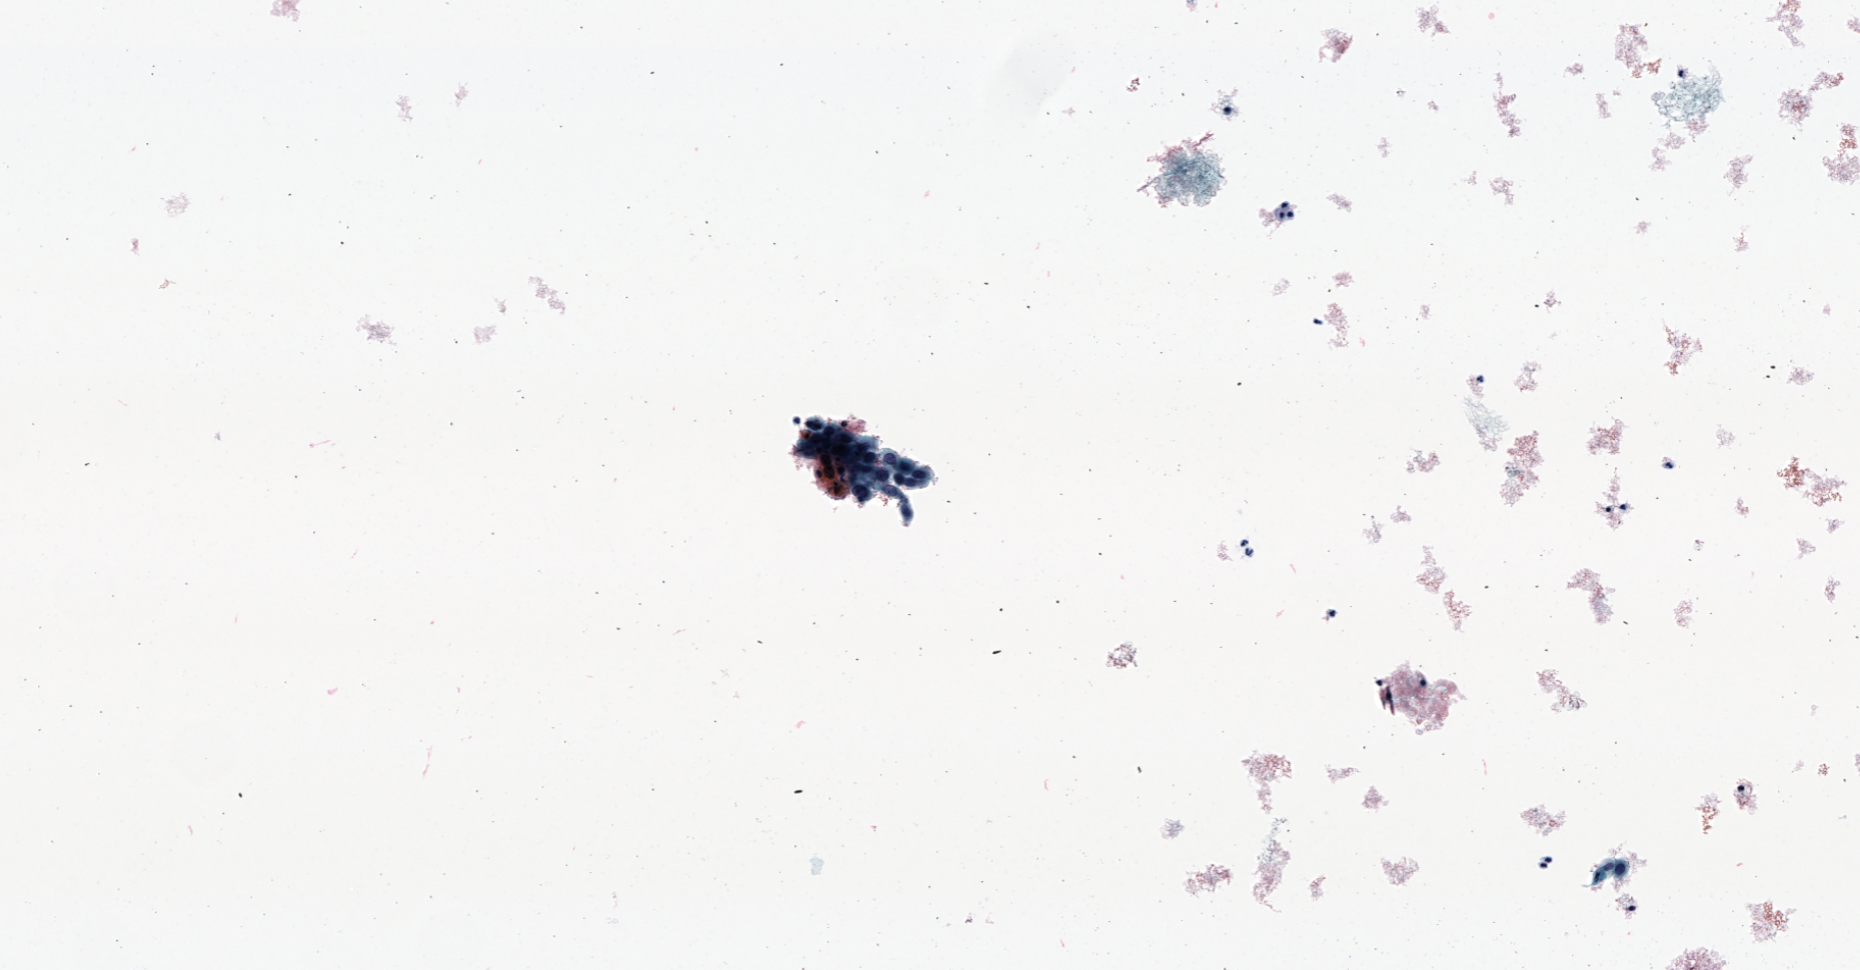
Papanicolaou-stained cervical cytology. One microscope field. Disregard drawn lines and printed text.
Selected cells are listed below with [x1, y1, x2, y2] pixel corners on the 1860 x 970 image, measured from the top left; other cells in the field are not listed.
Lymphocyte(s) at [1256, 178, 1313, 248]
Atypical squamous cells, cannot exclude HSIL (ASC-H) at [1583, 842, 1653, 906]